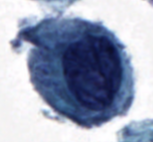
Cervical cytology, Papanicolaou stain.
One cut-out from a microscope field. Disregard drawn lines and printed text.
Interpretation: ASC-H.